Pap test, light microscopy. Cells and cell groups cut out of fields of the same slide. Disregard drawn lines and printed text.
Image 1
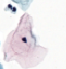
Superficial squamous cell(s). Category: normal cellular component.
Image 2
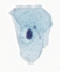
Read as intermediate squamous cell(s).
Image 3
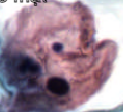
Low-grade squamous intraepithelial lesion (LSIL).
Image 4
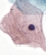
Seen here: superficial squamous cell(s) (category: normal cellular component).
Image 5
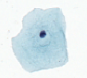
Superficial squamous cell(s).
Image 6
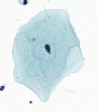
Read as superficial squamous cell(s).